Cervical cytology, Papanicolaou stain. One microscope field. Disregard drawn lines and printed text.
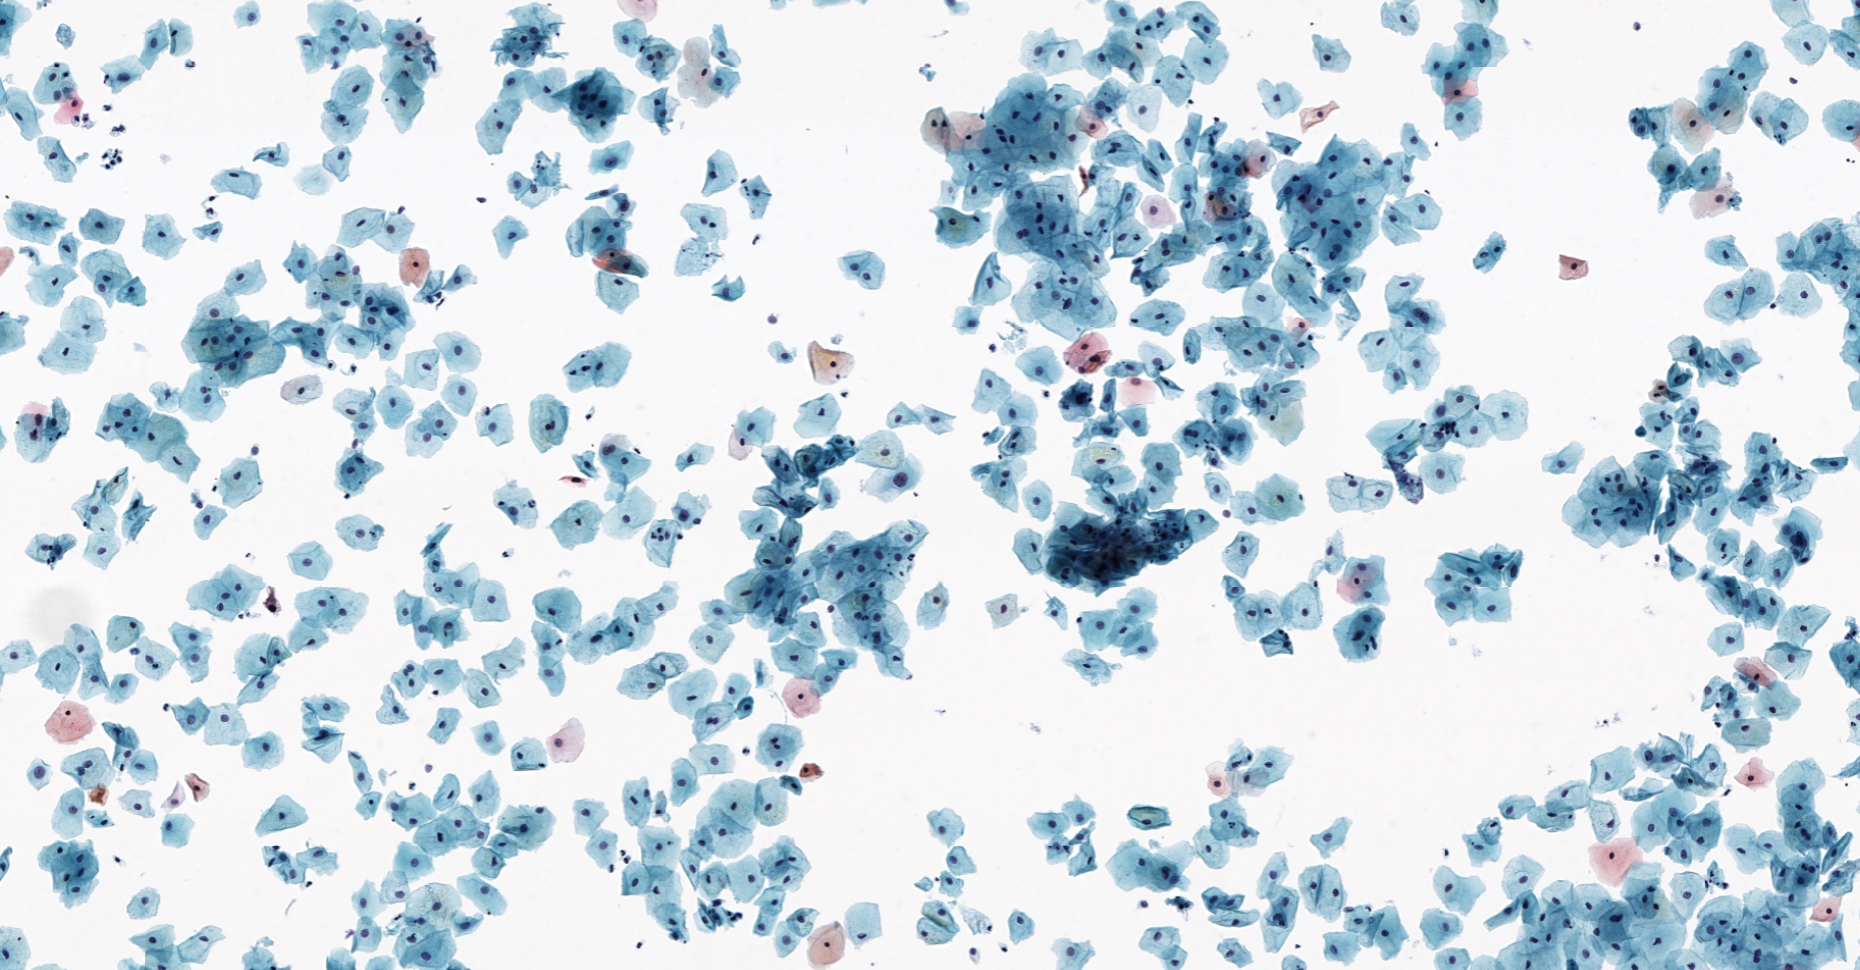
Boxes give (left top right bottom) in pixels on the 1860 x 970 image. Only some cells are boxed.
Low-grade squamous intraepithelial lesion (LSIL) at (865 443 928 504)